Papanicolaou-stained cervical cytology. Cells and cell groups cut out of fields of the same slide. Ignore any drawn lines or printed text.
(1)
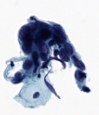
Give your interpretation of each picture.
Interpretation: high-grade squamous intraepithelial lesion (HSIL).
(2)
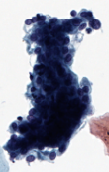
Interpretation: high-grade squamous intraepithelial lesion (HSIL).
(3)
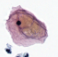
Superficial squamous cell(s). Category: normal cellular component.